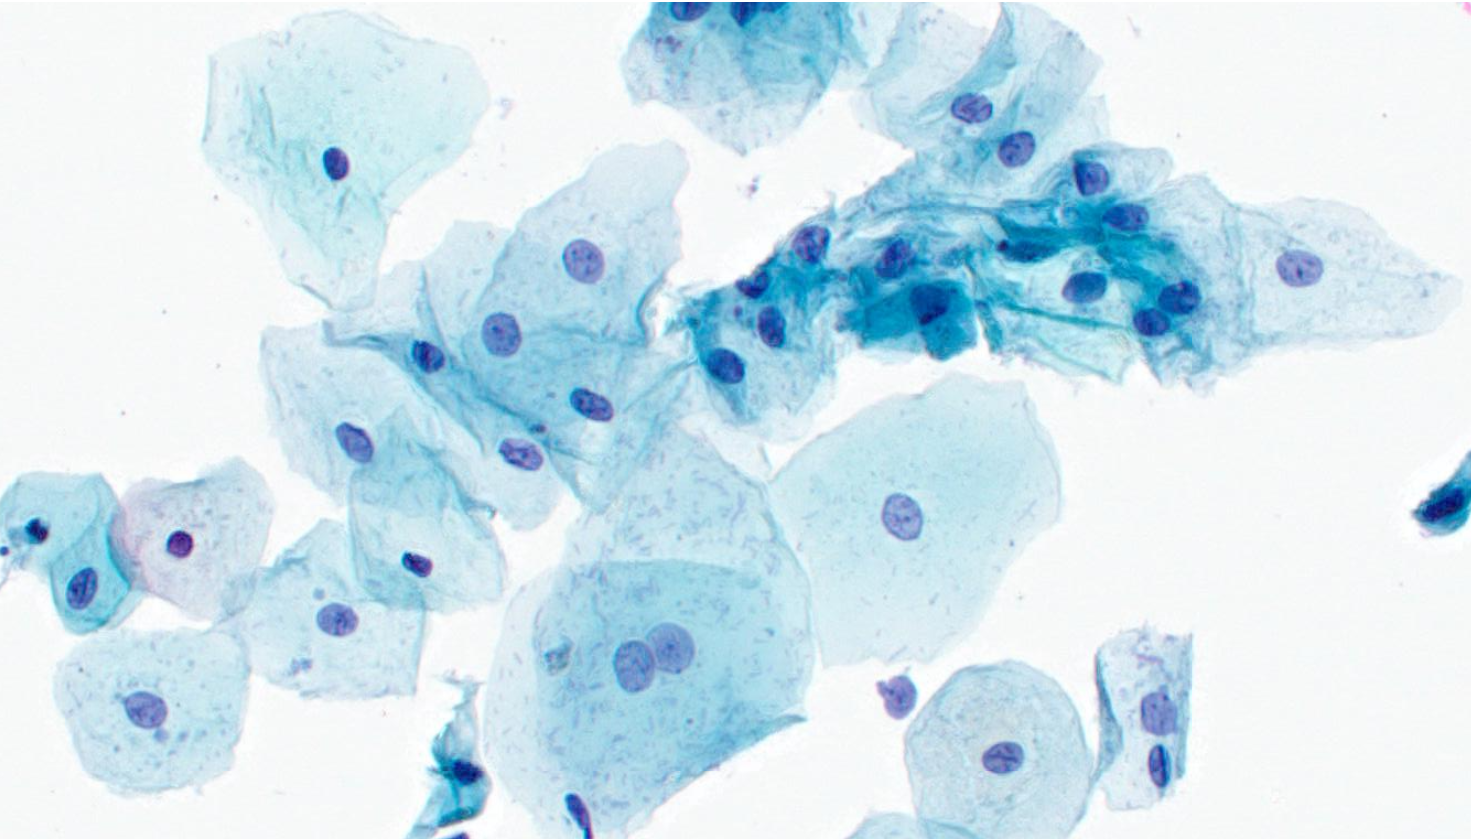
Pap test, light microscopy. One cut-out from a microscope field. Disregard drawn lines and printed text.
Intermediate squamous cell(s). Category: normal cellular component.